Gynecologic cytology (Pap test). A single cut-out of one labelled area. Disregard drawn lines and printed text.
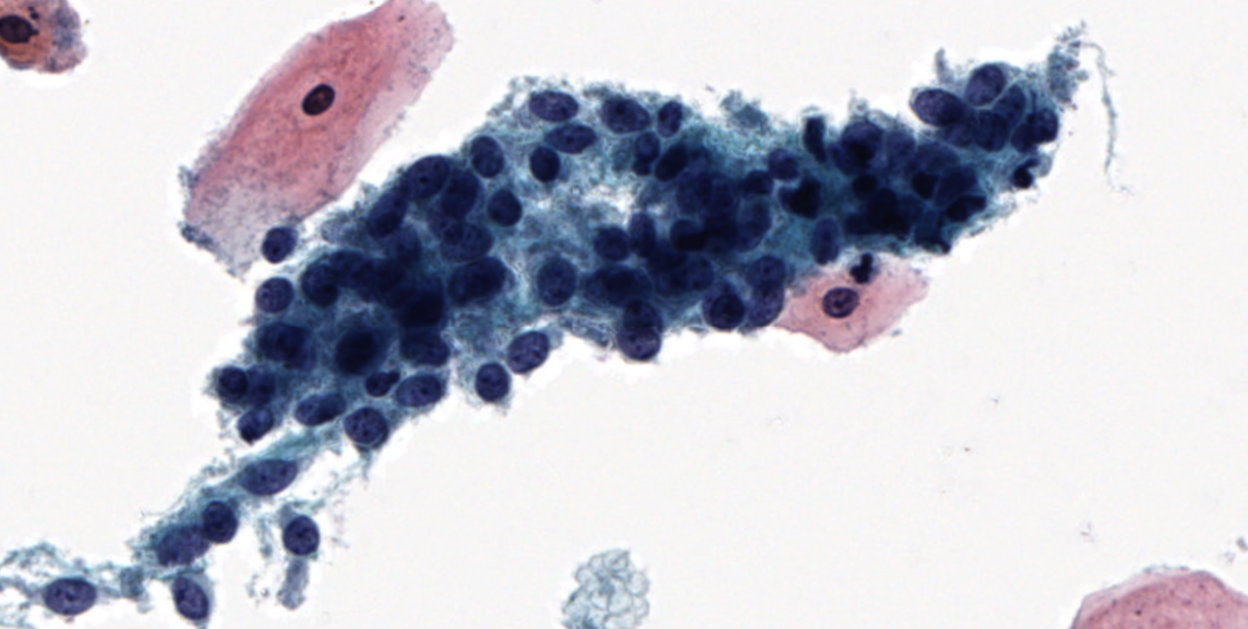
Endocervical cell(s).